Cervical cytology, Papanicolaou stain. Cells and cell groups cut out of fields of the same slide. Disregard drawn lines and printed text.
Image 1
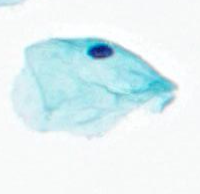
{"finding": "superficial squamous cell(s)", "category": "normal cellular component"}
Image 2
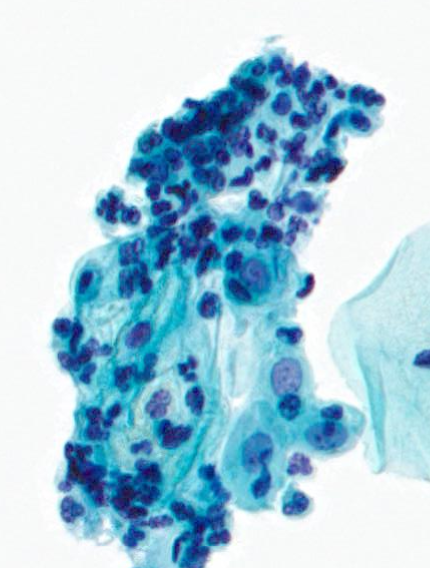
{"finding": "squamous metaplasia", "category": "non-neoplastic finding"}
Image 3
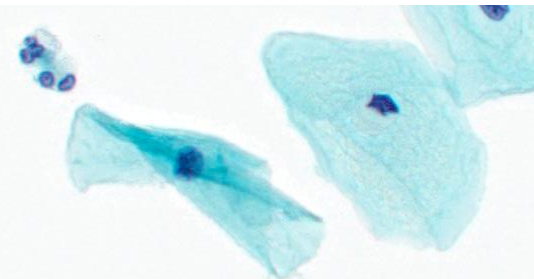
{"finding": "intermediate squamous cell(s)", "category": "normal cellular component"}
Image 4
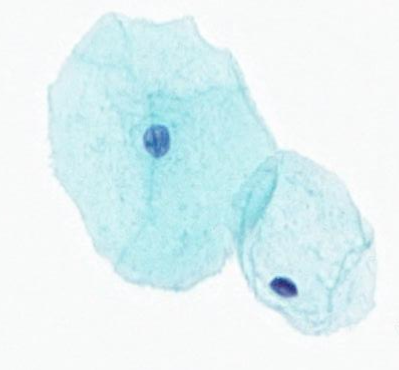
{"finding": "intermediate squamous cell(s)", "category": "normal cellular component"}
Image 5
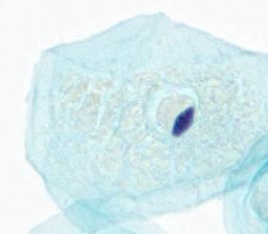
{"finding": "superficial squamous cell(s)", "category": "normal cellular component"}
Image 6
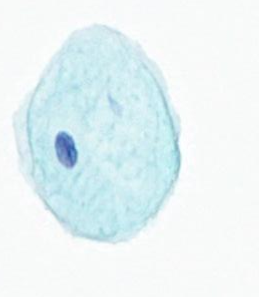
{"finding": "intermediate squamous cell(s)", "category": "normal cellular component"}
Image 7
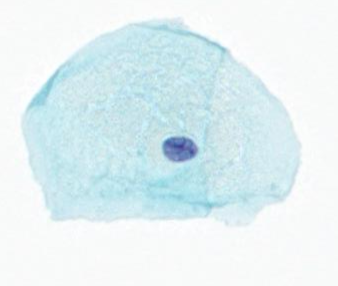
{"finding": "intermediate squamous cell(s)", "category": "normal cellular component"}
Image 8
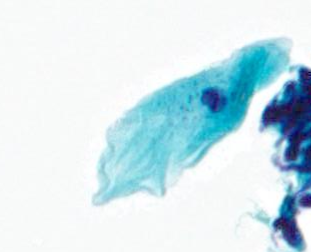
{"finding": "intermediate squamous cell(s)", "category": "normal cellular component"}